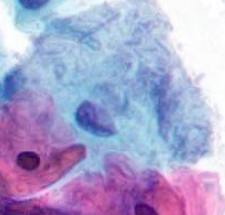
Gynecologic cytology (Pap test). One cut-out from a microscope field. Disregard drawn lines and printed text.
Gardnerella vaginalis.